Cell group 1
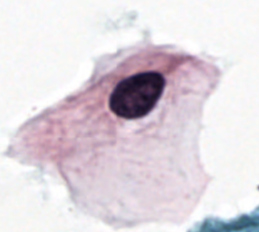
Papanicolaou-stained cervical cytology.
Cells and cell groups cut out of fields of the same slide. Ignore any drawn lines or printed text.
Atypical squamous cells of undetermined significance (ASC-US).
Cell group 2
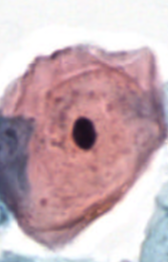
Read as superficial squamous cell(s).
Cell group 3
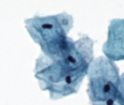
Superficial squamous cell(s). Category: normal cellular component.